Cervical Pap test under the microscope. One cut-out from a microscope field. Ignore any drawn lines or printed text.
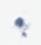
{"finding": "Trichomonas vaginalis", "category": "organism"}